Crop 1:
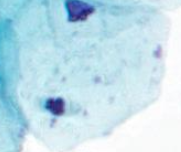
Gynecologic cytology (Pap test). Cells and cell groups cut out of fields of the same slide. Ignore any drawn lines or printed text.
Interpretation: superficial squamous cell(s).
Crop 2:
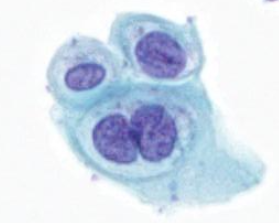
The finding here is ASC-US.
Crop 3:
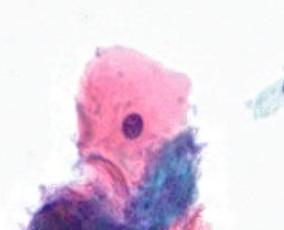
Read as superficial squamous cell(s).
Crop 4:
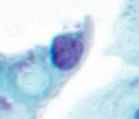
The finding here is squamous metaplasia.